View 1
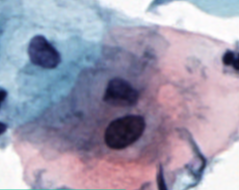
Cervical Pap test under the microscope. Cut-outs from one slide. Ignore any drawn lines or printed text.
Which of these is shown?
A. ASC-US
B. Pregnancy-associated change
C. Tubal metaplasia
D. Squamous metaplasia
A. ASC-US
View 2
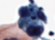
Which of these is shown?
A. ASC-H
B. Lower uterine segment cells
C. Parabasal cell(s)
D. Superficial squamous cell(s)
A. ASC-H